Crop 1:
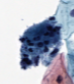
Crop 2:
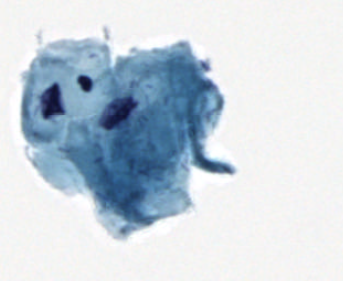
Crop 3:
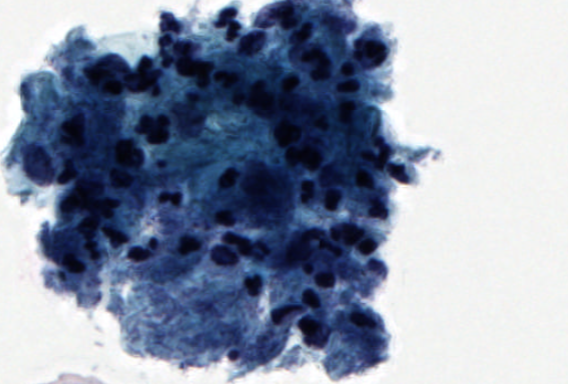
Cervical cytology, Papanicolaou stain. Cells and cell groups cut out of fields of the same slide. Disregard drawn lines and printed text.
Crop 1: neutrophil(s)
Crop 2: superficial squamous cell(s)
Crop 3: neutrophil(s)